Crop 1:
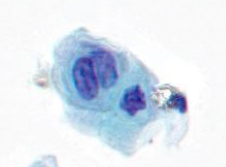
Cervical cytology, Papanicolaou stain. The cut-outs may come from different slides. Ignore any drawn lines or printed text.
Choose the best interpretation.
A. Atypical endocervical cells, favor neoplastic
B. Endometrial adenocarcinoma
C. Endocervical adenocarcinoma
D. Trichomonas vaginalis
A. Atypical endocervical cells, favor neoplastic
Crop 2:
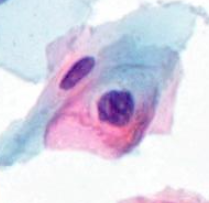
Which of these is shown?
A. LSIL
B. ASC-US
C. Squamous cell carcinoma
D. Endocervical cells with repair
A. LSIL